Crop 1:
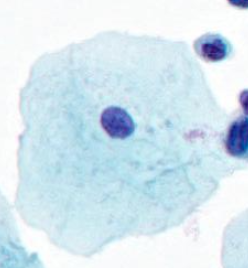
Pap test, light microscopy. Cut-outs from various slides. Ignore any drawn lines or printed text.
Finding: intermediate squamous cell(s)
Category: normal cellular component
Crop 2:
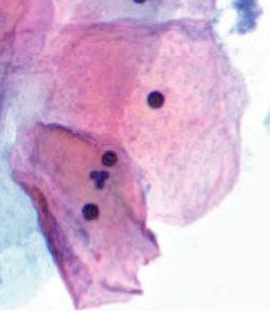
Finding: superficial squamous cell(s)
Category: normal cellular component
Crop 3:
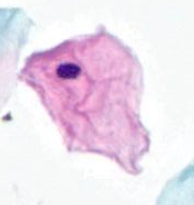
Finding: superficial squamous cell(s)
Category: normal cellular component